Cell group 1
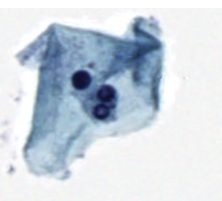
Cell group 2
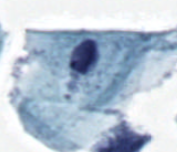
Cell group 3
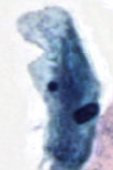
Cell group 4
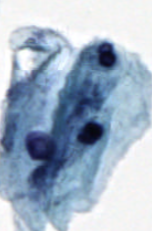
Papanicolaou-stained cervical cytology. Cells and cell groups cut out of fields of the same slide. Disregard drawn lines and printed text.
Cell group 1: superficial squamous cell(s)
Cell group 2: intermediate squamous cell(s)
Cell group 3: superficial squamous cell(s)
Cell group 4: superficial squamous cell(s)